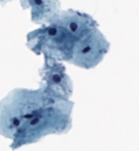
Pap test, light microscopy.
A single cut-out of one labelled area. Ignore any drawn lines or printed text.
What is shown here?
Gardnerella vaginalis (shift in flora suggestive of bacterial vaginosis). Category: organism.